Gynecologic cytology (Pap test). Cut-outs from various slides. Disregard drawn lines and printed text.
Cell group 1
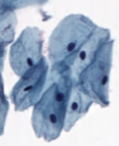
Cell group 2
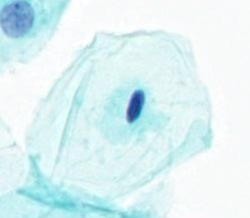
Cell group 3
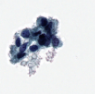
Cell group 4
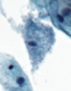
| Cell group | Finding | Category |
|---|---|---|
| 1 | intermediate squamous cell(s) | normal cellular component |
| 2 | superficial squamous cell(s) | normal cellular component |
| 3 | high-grade squamous intraepithelial lesion (HSIL) | epithelial cell abnormality, squamous |
| 4 | Gardnerella vaginalis (shift in flora suggestive of bacterial vaginosis) | organism |